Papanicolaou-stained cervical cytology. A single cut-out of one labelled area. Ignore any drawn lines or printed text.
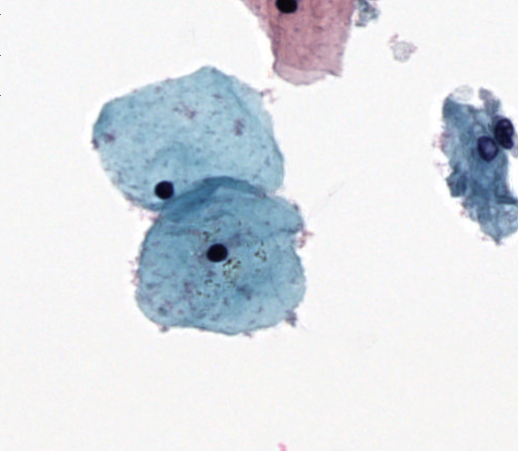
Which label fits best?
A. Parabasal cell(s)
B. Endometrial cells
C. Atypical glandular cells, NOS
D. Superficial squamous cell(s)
D. Superficial squamous cell(s)